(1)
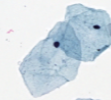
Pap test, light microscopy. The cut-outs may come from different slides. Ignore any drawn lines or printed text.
The finding here is superficial squamous cell(s).
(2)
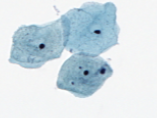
This shows superficial squamous cell(s).
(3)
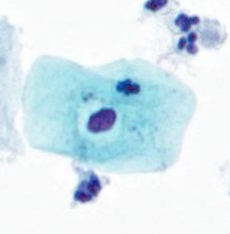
Squamous cell(s) with a perinuclear halo.
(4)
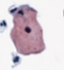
Read as superficial squamous cell(s).